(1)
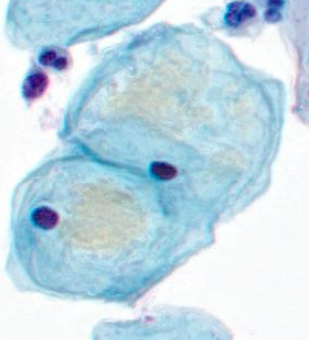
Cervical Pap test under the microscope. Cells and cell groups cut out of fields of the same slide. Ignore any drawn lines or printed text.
Superficial squamous cell(s).
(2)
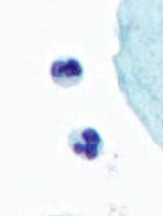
This shows neutrophil(s).
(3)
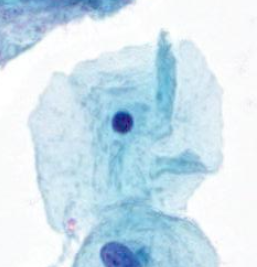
Seen here: superficial squamous cell(s) (category: normal cellular component).
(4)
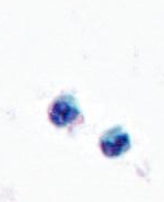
This shows neutrophil(s).
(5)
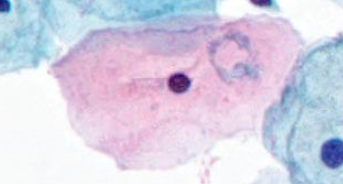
The finding here is superficial squamous cell(s).
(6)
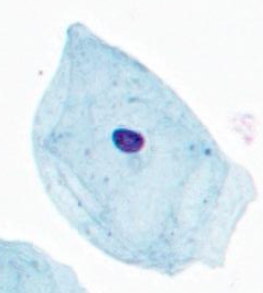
This shows superficial squamous cell(s).
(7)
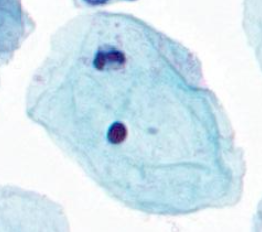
Interpretation: superficial squamous cell(s).
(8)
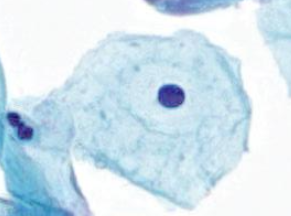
This shows superficial squamous cell(s).